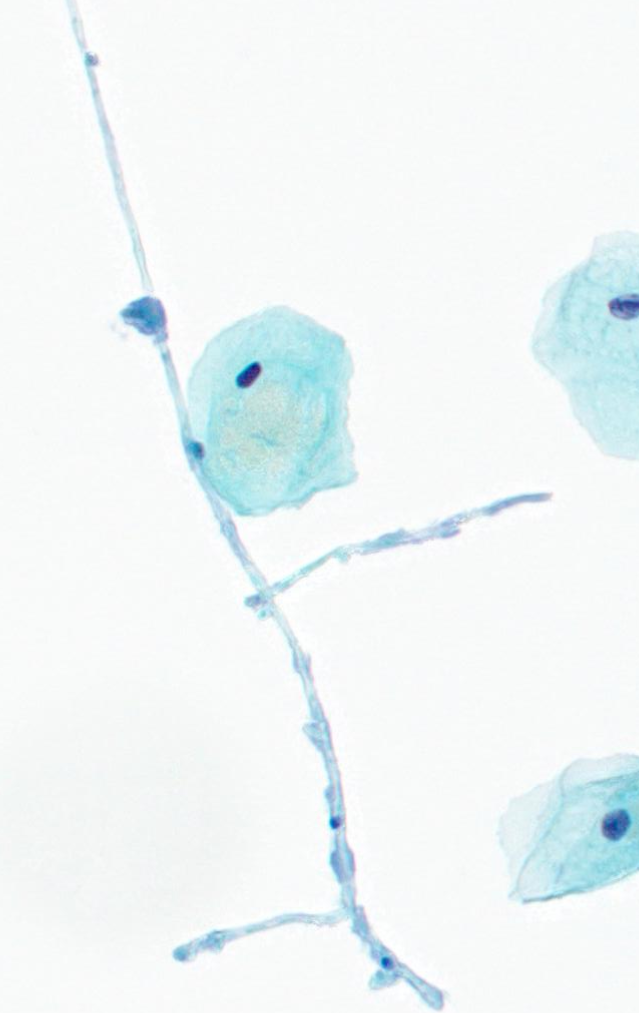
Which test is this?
Papanicolaou-stained cervical cytology.
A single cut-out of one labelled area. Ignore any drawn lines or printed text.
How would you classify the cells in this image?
Interpretation: fungal organisms morphologically consistent with Candida spp.